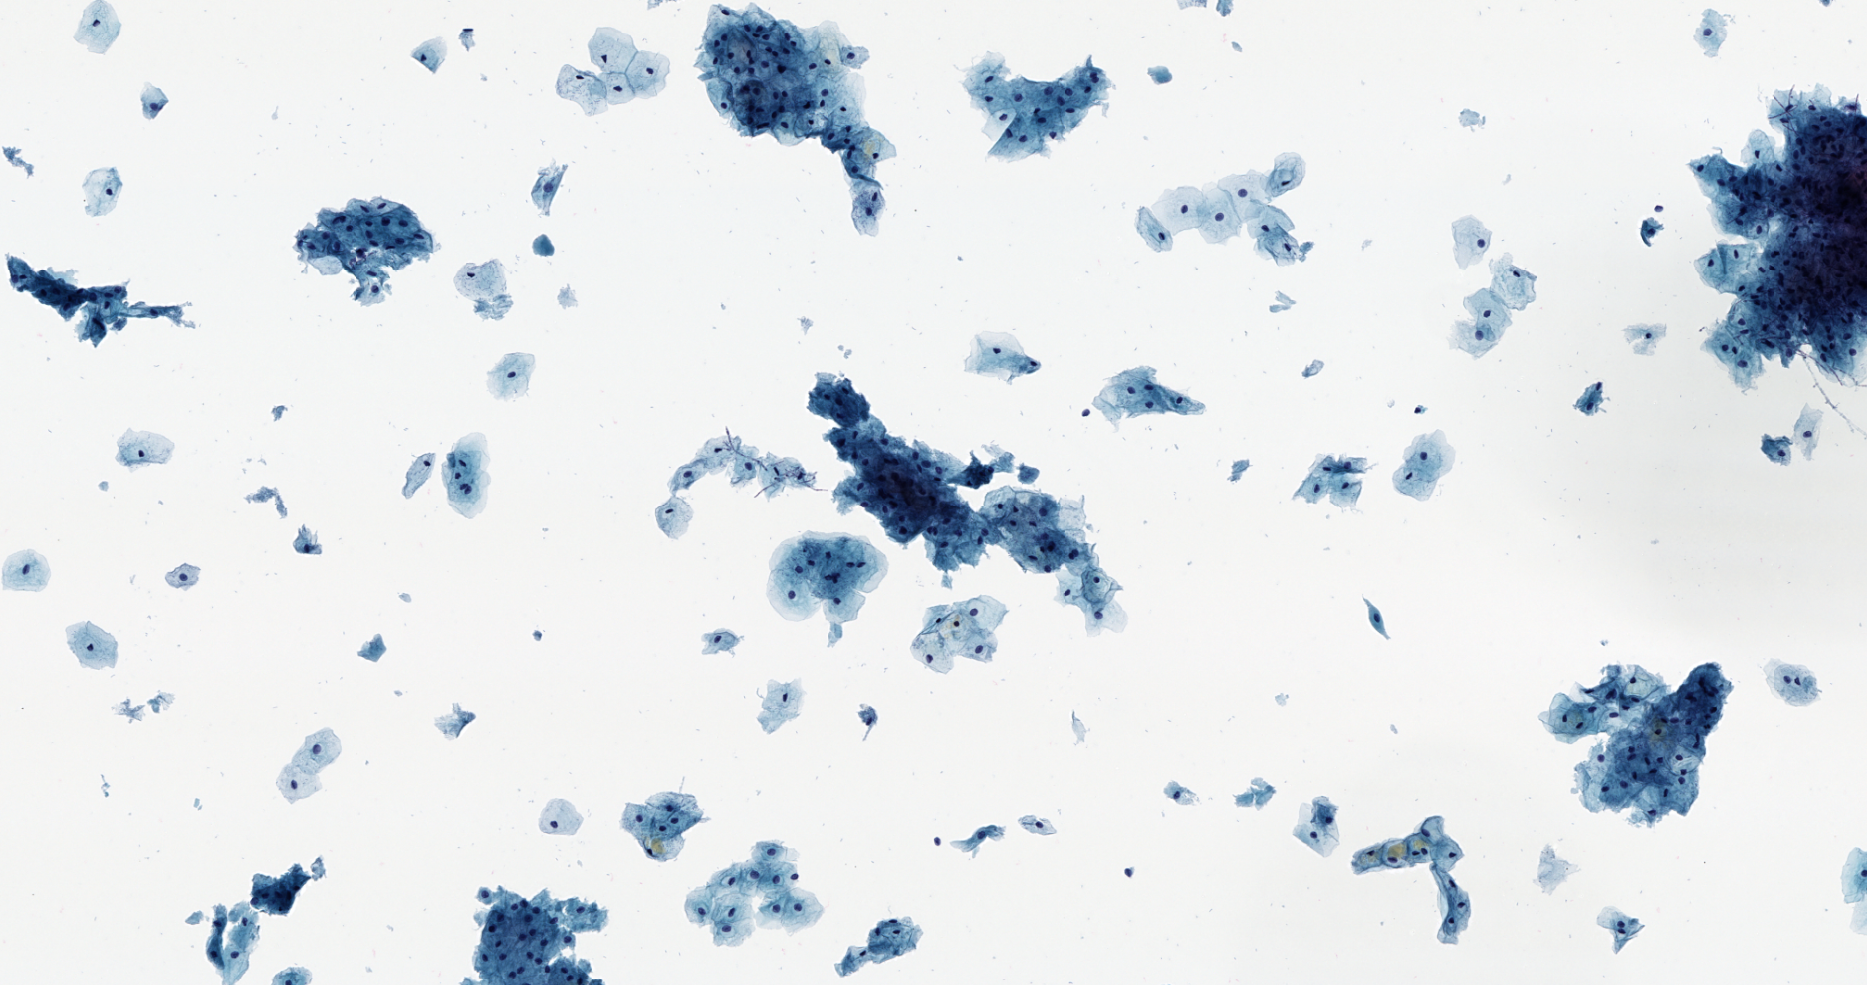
Pap test, light microscopy.
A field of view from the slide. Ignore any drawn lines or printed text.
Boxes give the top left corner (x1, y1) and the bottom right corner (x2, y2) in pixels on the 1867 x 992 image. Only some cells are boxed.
- x1=666, y1=384, x2=847, y2=518: fungal organisms morphologically consistent with Candida spp.
- x1=895, y1=592, x2=1043, y2=675: intermediate squamous cell(s)
- x1=1756, y1=48, x2=1863, y2=453: fungal organisms morphologically consistent with Candida spp.